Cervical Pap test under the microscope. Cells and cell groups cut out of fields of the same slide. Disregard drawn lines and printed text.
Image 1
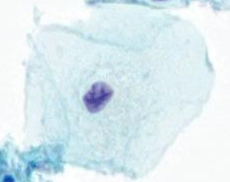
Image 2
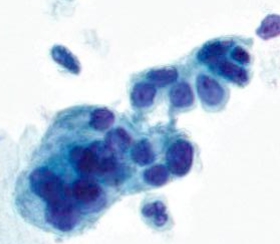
Image 1: intermediate squamous cell(s)
Image 2: atypical glandular cells, favor neoplastic (AGC-FN)